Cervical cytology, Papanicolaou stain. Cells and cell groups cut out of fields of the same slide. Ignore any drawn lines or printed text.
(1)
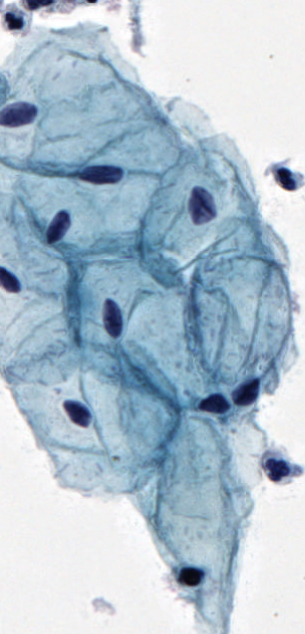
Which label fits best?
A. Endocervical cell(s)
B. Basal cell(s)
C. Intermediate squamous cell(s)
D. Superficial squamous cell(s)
C. Intermediate squamous cell(s)
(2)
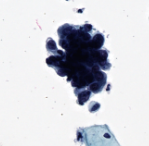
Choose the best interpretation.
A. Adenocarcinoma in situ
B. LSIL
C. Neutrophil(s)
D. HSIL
A. Adenocarcinoma in situ